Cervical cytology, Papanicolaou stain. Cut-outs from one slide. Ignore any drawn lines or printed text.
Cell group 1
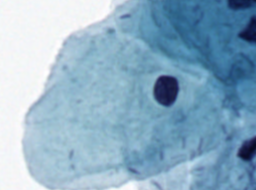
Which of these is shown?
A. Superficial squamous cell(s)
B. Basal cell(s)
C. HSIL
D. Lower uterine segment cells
A. Superficial squamous cell(s)
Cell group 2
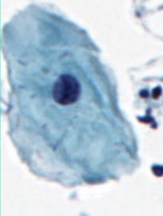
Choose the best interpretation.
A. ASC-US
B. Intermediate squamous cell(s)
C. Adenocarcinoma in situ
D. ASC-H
B. Intermediate squamous cell(s)